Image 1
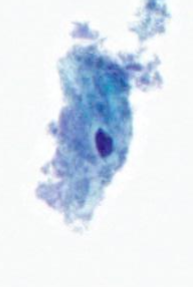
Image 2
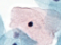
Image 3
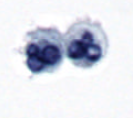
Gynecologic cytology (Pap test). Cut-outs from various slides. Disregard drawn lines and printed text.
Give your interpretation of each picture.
Image 1: shift in flora suggestive of bacterial vaginosis
Image 2: superficial squamous cell(s)
Image 3: polymorphonuclear neutrophil(s)